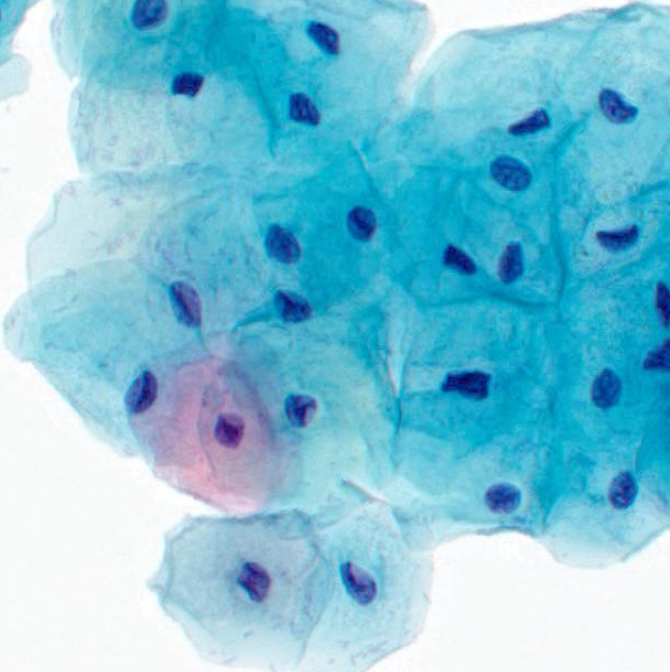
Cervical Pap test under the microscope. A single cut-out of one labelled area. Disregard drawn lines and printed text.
Intermediate squamous cell(s). Category: normal cellular component.